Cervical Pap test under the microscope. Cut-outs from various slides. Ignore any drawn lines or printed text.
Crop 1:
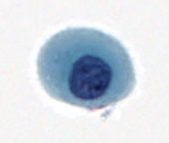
{"finding": "parabasal cell(s)", "category": "normal cellular component"}
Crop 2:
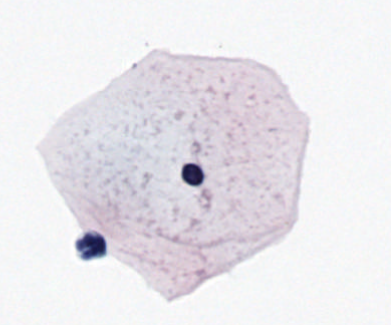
{"finding": "superficial squamous cell(s)", "category": "normal cellular component"}